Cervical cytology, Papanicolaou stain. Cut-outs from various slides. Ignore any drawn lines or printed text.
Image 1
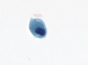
Interpretation: squamous metaplasia.
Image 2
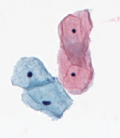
The finding here is superficial squamous cell(s).
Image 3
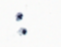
Interpretation: neutrophil(s).
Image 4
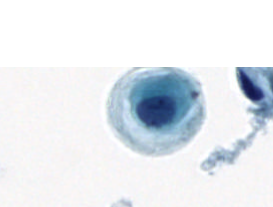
Read as parabasal cell(s).
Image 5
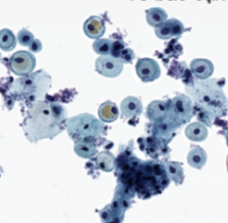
This shows parabasal cell(s).